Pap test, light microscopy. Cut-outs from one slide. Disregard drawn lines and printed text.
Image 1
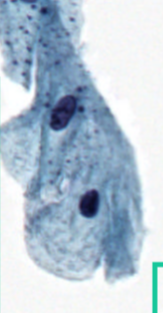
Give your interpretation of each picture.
Seen here: intermediate squamous cell(s) (category: normal cellular component).
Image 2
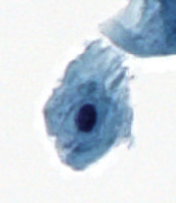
Seen here: intermediate squamous cell(s) (category: normal cellular component).
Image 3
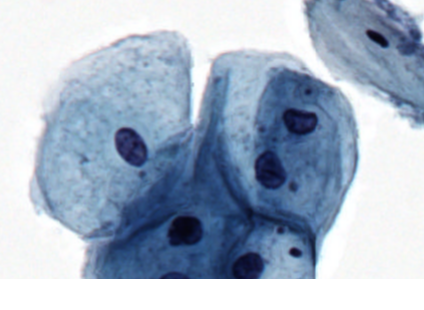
Interpretation: intermediate squamous cell(s).
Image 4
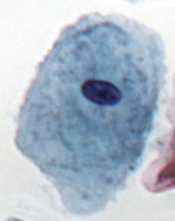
Intermediate squamous cell(s). Category: normal cellular component.
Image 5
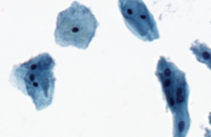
Seen here: intermediate squamous cell(s) (category: normal cellular component).